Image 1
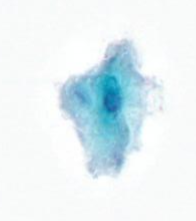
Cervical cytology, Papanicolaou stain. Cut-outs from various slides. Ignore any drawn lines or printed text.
Interpretation: Trichomonas vaginalis.
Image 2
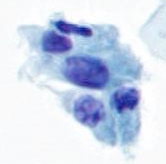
This shows high-grade squamous intraepithelial lesion (HSIL).
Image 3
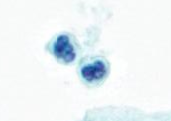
The finding here is polymorphonuclear neutrophil(s).
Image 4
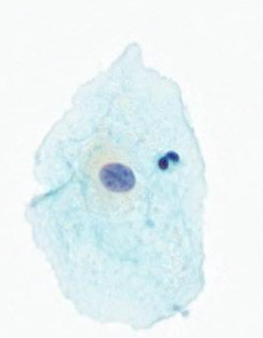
Intermediate squamous cell(s). Category: normal cellular component.
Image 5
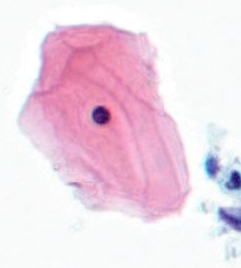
Interpretation: superficial squamous cell(s).
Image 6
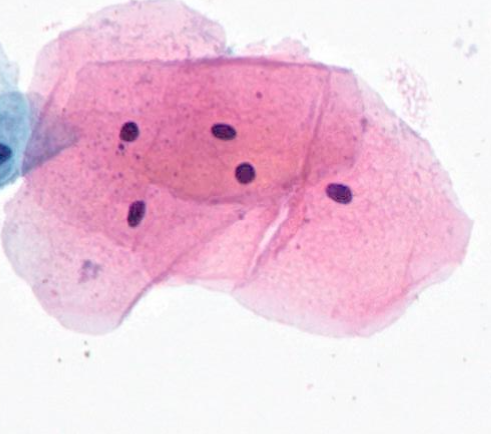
Superficial squamous cell(s).